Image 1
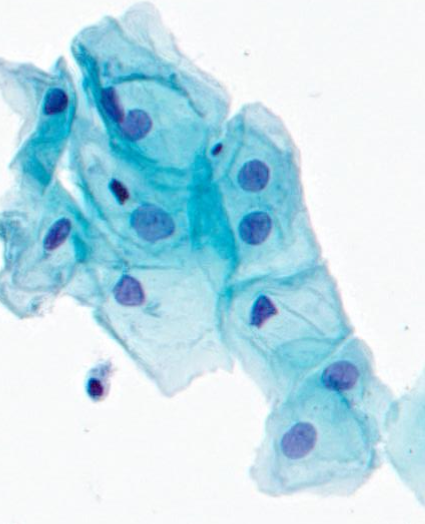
Pap test, light microscopy.
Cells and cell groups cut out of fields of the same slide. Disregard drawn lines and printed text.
This shows low-grade squamous intraepithelial lesion (LSIL).
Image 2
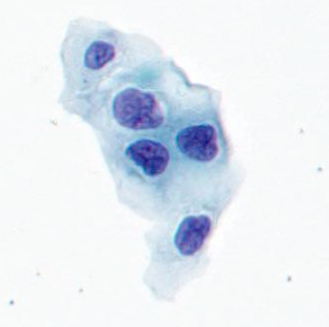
Low-grade squamous intraepithelial lesion (LSIL). Category: epithelial cell abnormality, squamous.
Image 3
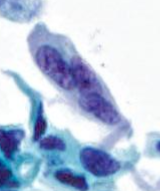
The finding here is HSIL.
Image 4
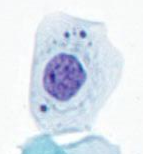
ASC-H.
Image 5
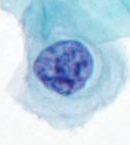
HSIL.
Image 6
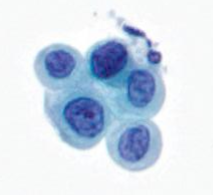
Read as HSIL.